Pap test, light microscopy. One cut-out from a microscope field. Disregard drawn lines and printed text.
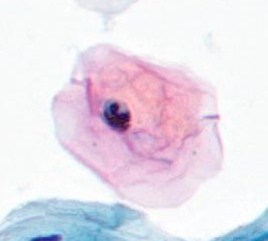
This shows superficial squamous cell(s).